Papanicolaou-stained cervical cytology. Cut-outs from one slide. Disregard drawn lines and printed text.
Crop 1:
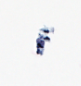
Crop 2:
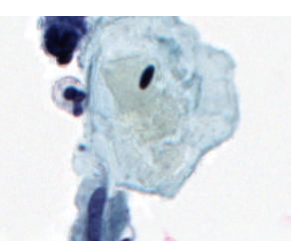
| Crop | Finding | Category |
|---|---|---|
| 1 | polymorphonuclear neutrophil(s) | - |
| 2 | superficial squamous cell(s) | normal cellular component |